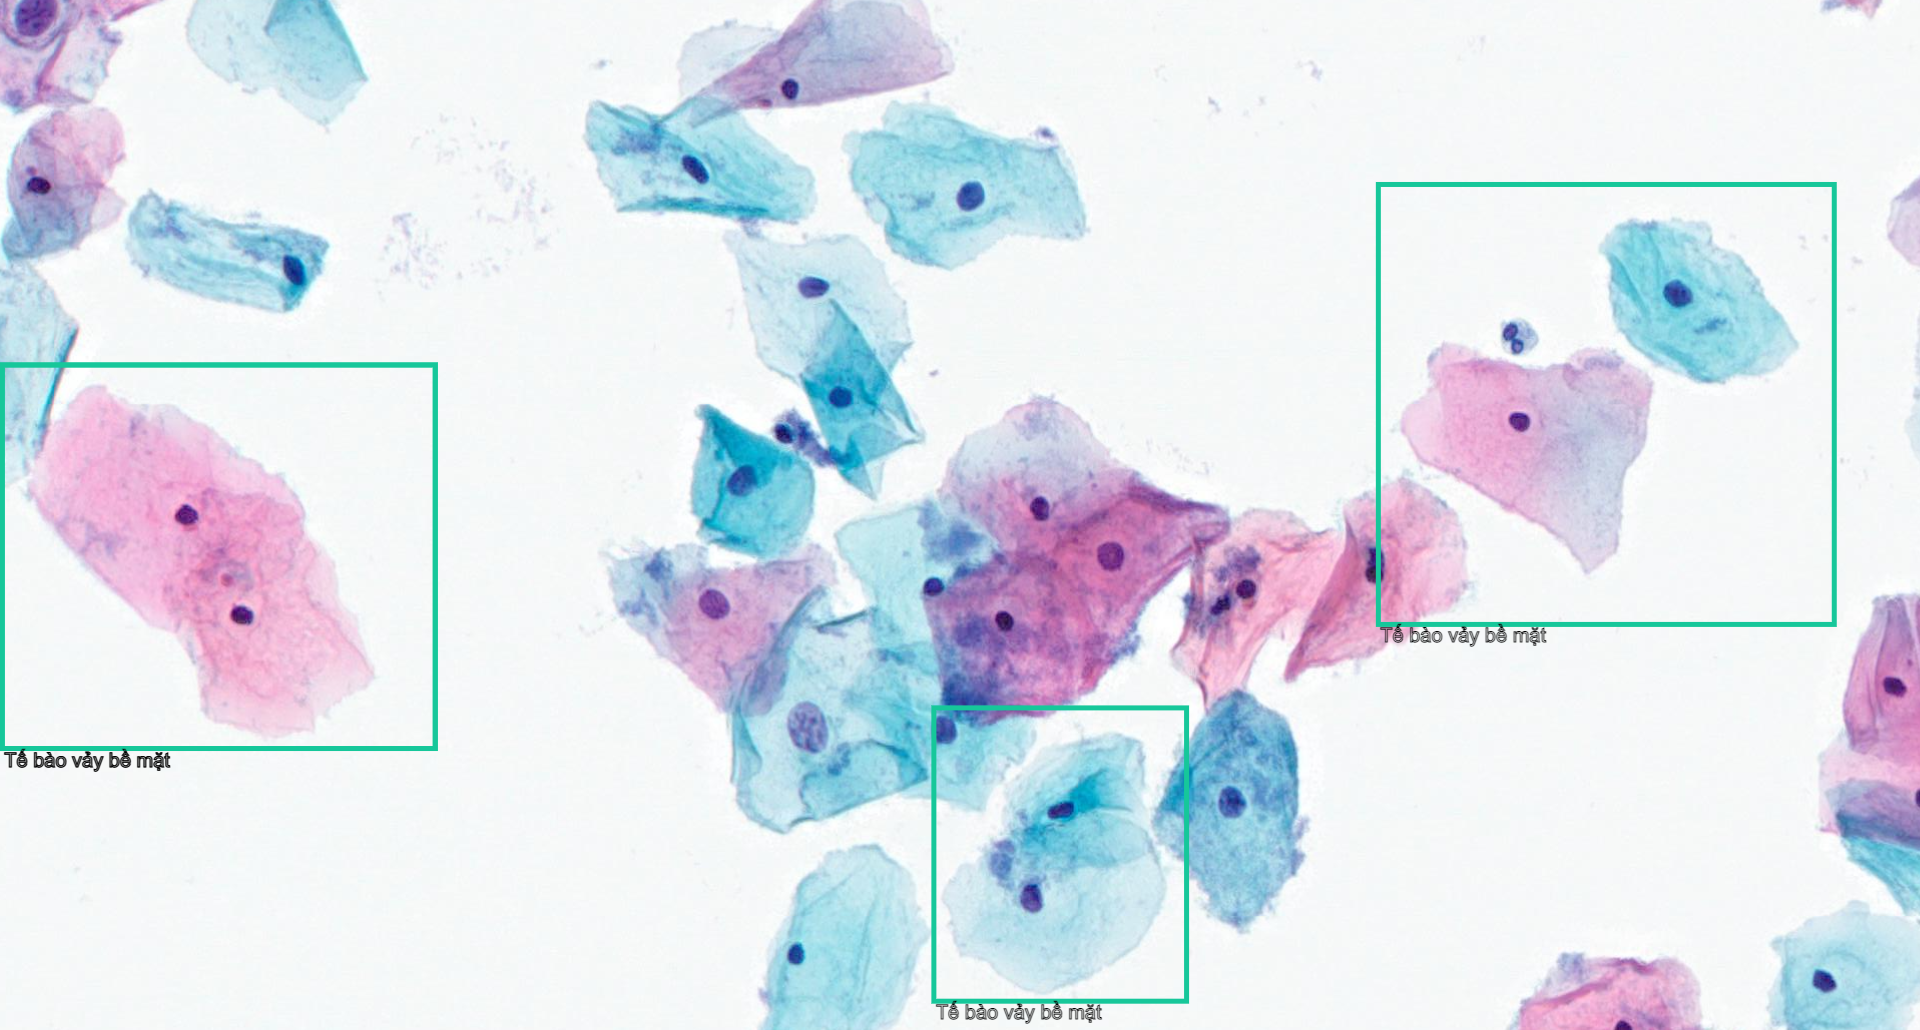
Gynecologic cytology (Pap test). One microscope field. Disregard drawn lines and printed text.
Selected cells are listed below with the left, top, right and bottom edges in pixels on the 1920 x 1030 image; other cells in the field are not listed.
1. Superficial squamous cell(s): left=2, top=365, right=435, bottom=749
2. Superficial squamous cell(s): left=564, top=0, right=950, bottom=236
3. Intermediate squamous cell(s): left=600, top=392, right=929, bottom=839
4. Intermediate squamous cell(s): left=828, top=76, right=1128, bottom=279
5. Superficial squamous cell(s): left=934, top=708, right=1187, bottom=1001
6. Superficial squamous cell(s): left=1378, top=184, right=1834, bottom=624